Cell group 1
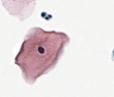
Papanicolaou-stained cervical cytology.
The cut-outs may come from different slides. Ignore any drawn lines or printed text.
{"finding": "superficial squamous cell(s)", "category": "normal cellular component"}
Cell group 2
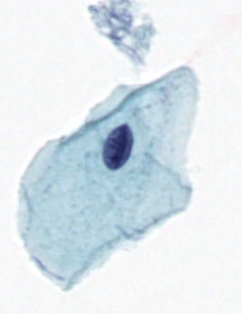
{"finding": "intermediate squamous cell(s)", "category": "normal cellular component"}